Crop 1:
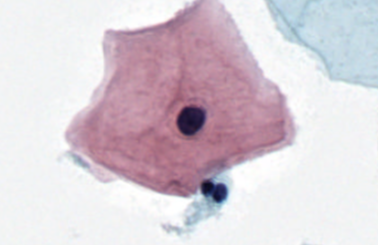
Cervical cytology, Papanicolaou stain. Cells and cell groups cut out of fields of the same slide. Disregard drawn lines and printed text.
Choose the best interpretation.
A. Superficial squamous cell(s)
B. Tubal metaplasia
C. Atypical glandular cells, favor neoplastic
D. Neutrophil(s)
A. Superficial squamous cell(s)
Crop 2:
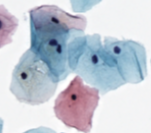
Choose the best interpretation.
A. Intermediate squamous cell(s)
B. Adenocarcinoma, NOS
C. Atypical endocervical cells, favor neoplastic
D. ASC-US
A. Intermediate squamous cell(s)
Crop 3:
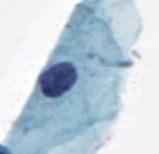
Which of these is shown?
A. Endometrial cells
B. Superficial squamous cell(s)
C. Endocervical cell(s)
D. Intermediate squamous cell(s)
D. Intermediate squamous cell(s)